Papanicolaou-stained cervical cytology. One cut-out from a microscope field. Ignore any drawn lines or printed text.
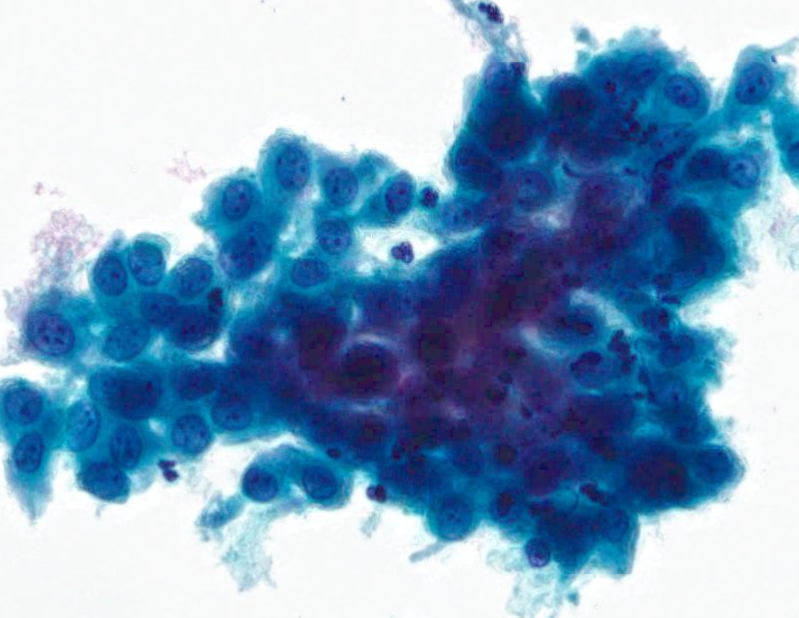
Read as squamous metaplasia.